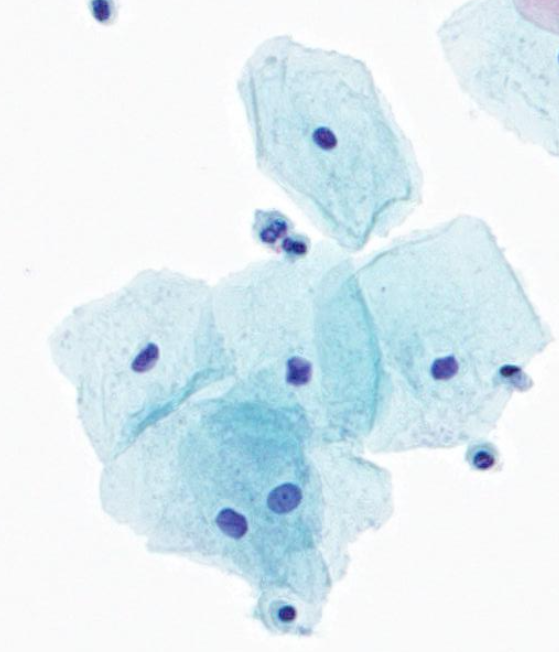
Pap test, light microscopy.
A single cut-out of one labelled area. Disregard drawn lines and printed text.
The finding here is intermediate squamous cell(s).